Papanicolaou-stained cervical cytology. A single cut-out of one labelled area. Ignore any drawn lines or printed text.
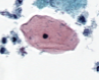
This shows superficial squamous cell(s).